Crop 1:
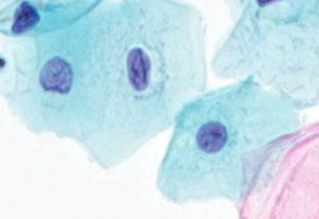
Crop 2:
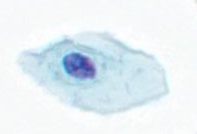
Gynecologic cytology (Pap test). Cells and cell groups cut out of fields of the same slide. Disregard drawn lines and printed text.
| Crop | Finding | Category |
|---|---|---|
| 1 | intermediate squamous cell(s) | normal cellular component |
| 2 | intermediate squamous cell(s) | normal cellular component |